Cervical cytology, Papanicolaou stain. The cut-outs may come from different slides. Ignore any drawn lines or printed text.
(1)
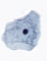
Read as superficial squamous cell(s).
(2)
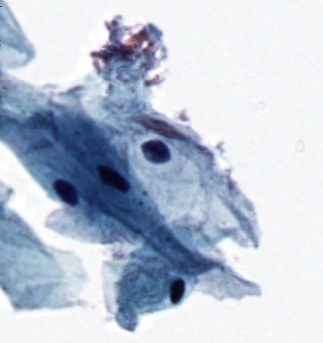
Intermediate squamous cell(s).
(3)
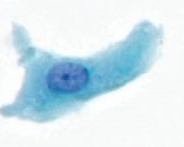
The finding here is squamous metaplasia.